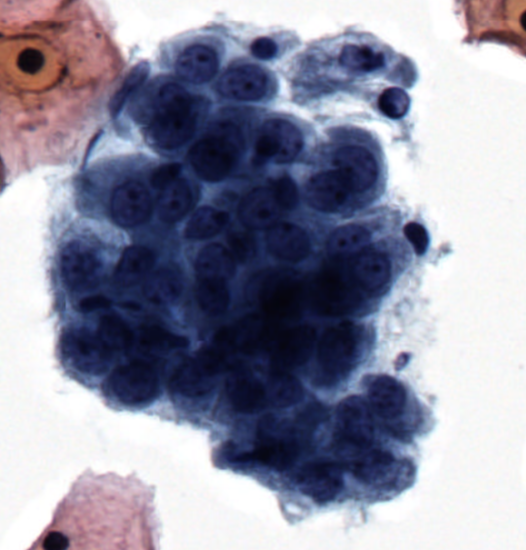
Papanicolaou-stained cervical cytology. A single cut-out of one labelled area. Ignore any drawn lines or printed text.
Read as endocervical glandular cell(s).